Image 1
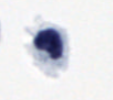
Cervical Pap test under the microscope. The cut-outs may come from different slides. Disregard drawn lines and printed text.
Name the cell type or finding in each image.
The finding here is polymorphonuclear neutrophil(s).
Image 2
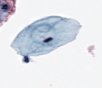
This shows intermediate squamous cell(s).
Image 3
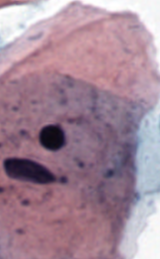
The finding here is superficial squamous cell(s).
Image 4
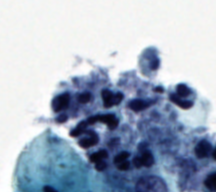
This shows polymorphonuclear neutrophil(s).
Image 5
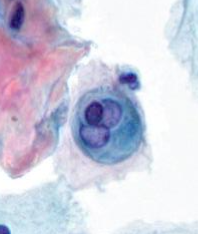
Seen here: atypical squamous cells, cannot exclude HSIL (ASC-H) (category: epithelial cell abnormality, squamous).
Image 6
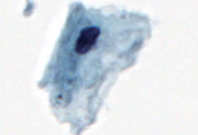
The finding here is superficial squamous cell(s).
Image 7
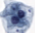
LSIL. Category: epithelial cell abnormality, squamous.
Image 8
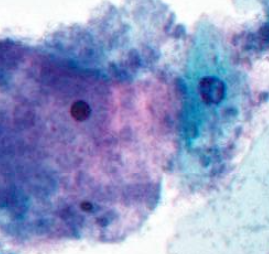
The finding here is shift in flora suggestive of bacterial vaginosis.